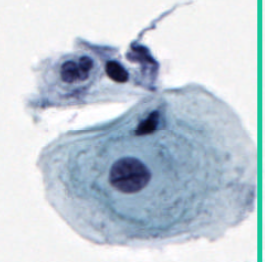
Papanicolaou-stained cervical cytology.
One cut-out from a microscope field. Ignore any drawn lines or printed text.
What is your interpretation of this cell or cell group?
This shows intermediate squamous cell(s).